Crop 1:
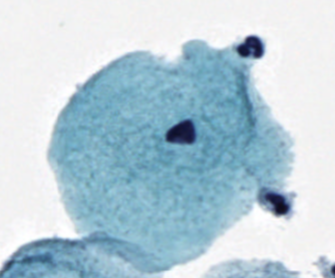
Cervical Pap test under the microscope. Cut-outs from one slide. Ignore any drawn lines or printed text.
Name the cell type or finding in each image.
The finding here is superficial squamous cell(s).
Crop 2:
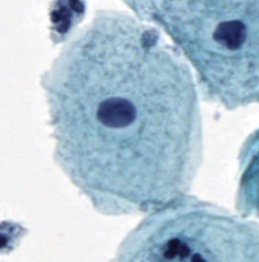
This shows intermediate squamous cell(s).